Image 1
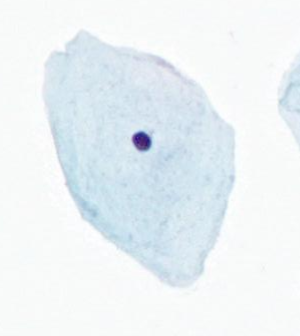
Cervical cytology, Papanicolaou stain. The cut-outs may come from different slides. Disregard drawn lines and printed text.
Finding: superficial squamous cell(s)
Category: normal cellular component
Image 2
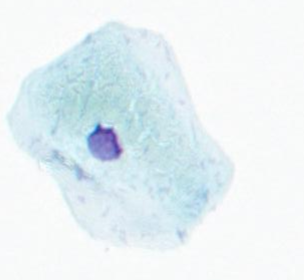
Finding: ASC-US
Category: epithelial cell abnormality, squamous
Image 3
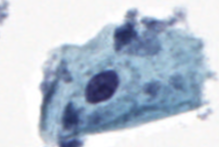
Finding: intermediate squamous cell(s)
Category: normal cellular component
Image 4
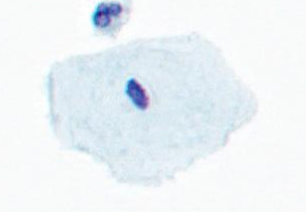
Finding: superficial squamous cell(s)
Category: normal cellular component
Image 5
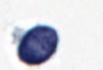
Finding: basal cell(s)
Category: normal cellular component
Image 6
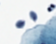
Finding: Trichomonas vaginalis
Category: organism
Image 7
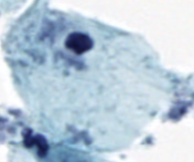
Finding: superficial squamous cell(s)
Category: normal cellular component
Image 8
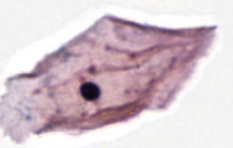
Finding: superficial squamous cell(s)
Category: normal cellular component